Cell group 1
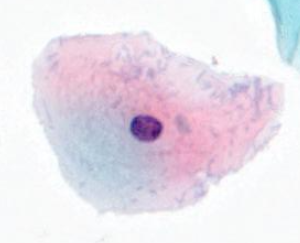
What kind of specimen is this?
Cervical cytology, Papanicolaou stain.
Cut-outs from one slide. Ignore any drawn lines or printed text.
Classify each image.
The finding here is superficial squamous cell(s).
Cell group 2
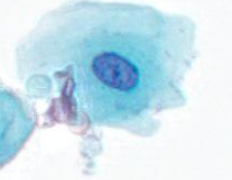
Intermediate squamous cell(s). Category: normal cellular component.
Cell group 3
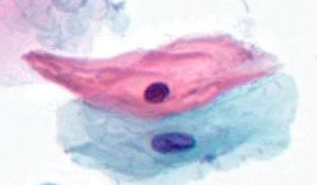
Superficial squamous cell(s). Category: normal cellular component.
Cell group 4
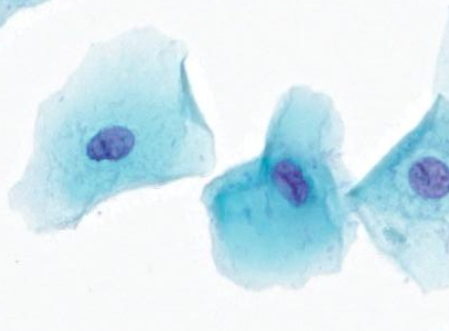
Intermediate squamous cell(s). Category: normal cellular component.
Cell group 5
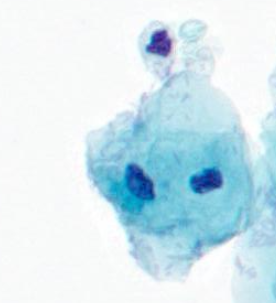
Seen here: superficial squamous cell(s) (category: normal cellular component).
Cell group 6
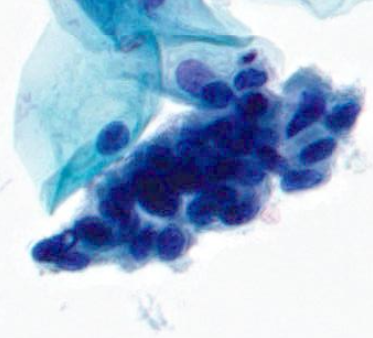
Read as endocervical glandular cell(s).